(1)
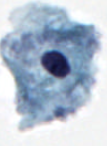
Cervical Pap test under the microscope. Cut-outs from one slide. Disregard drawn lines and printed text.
Interpretation: superficial squamous cell(s).
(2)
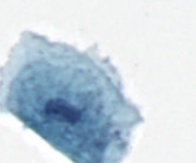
This shows superficial squamous cell(s).
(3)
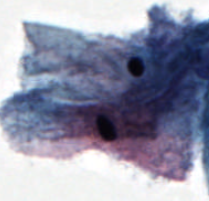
Interpretation: superficial squamous cell(s).
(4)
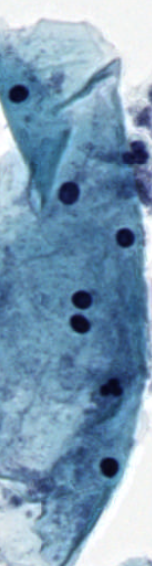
Read as superficial squamous cell(s).
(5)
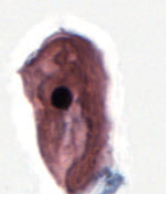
Superficial squamous cell(s). Category: normal cellular component.
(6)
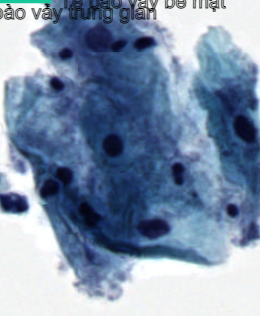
Intermediate squamous cell(s).